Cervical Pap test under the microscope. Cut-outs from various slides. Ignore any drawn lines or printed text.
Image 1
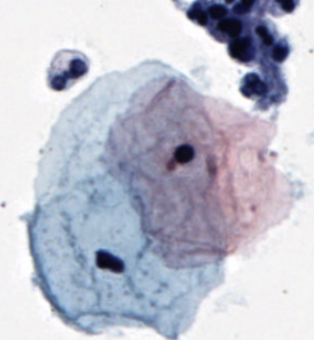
Superficial squamous cell(s).
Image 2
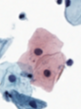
This shows superficial squamous cell(s).
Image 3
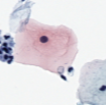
Superficial squamous cell(s).
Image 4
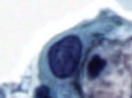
High-grade squamous intraepithelial lesion (HSIL). Category: epithelial cell abnormality, squamous.